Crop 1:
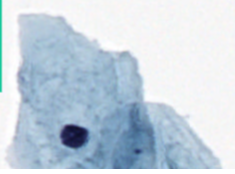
Pap test, light microscopy.
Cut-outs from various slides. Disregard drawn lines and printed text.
Interpretation: intermediate squamous cell(s).
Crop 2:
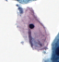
Superficial squamous cell(s). Category: normal cellular component.
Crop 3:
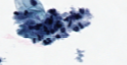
Read as polymorphonuclear neutrophil(s).
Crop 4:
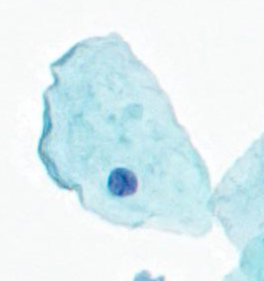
Seen here: intermediate squamous cell(s) (category: normal cellular component).
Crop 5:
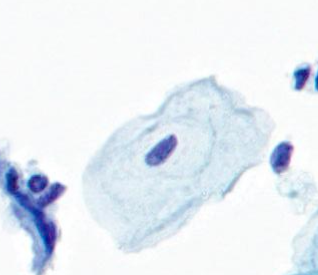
Intermediate squamous cell(s). Category: normal cellular component.
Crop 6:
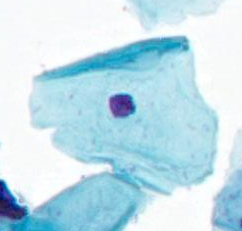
Interpretation: intermediate squamous cell(s).
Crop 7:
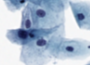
Intermediate squamous cell(s).
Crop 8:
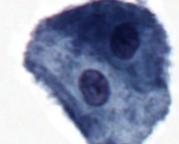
Interpretation: intermediate squamous cell(s).